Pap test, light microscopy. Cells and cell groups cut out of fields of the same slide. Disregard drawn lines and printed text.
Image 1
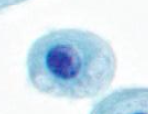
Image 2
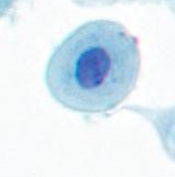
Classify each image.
Image 1: intermediate squamous cell(s)
Image 2: parabasal cell(s)